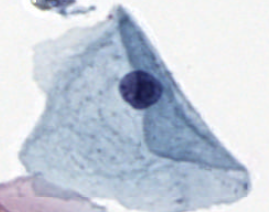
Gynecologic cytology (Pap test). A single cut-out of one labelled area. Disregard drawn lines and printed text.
Intermediate squamous cell(s).